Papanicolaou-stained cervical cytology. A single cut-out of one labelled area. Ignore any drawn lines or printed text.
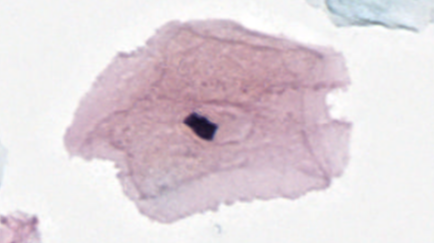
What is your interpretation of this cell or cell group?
Read as superficial squamous cell(s).